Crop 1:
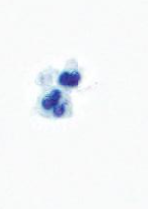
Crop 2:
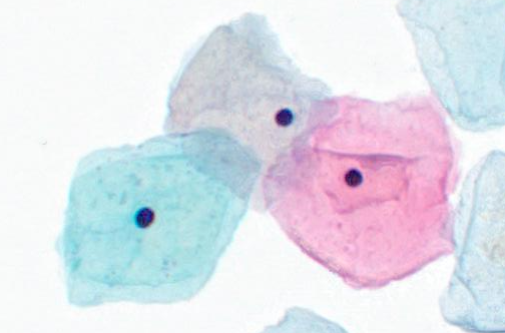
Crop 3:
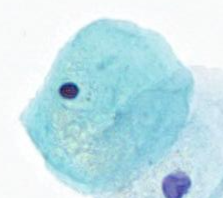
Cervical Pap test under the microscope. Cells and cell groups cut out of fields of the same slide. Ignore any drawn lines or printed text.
Crop 1: polymorphonuclear neutrophil(s)
Crop 2: superficial squamous cell(s)
Crop 3: superficial squamous cell(s)